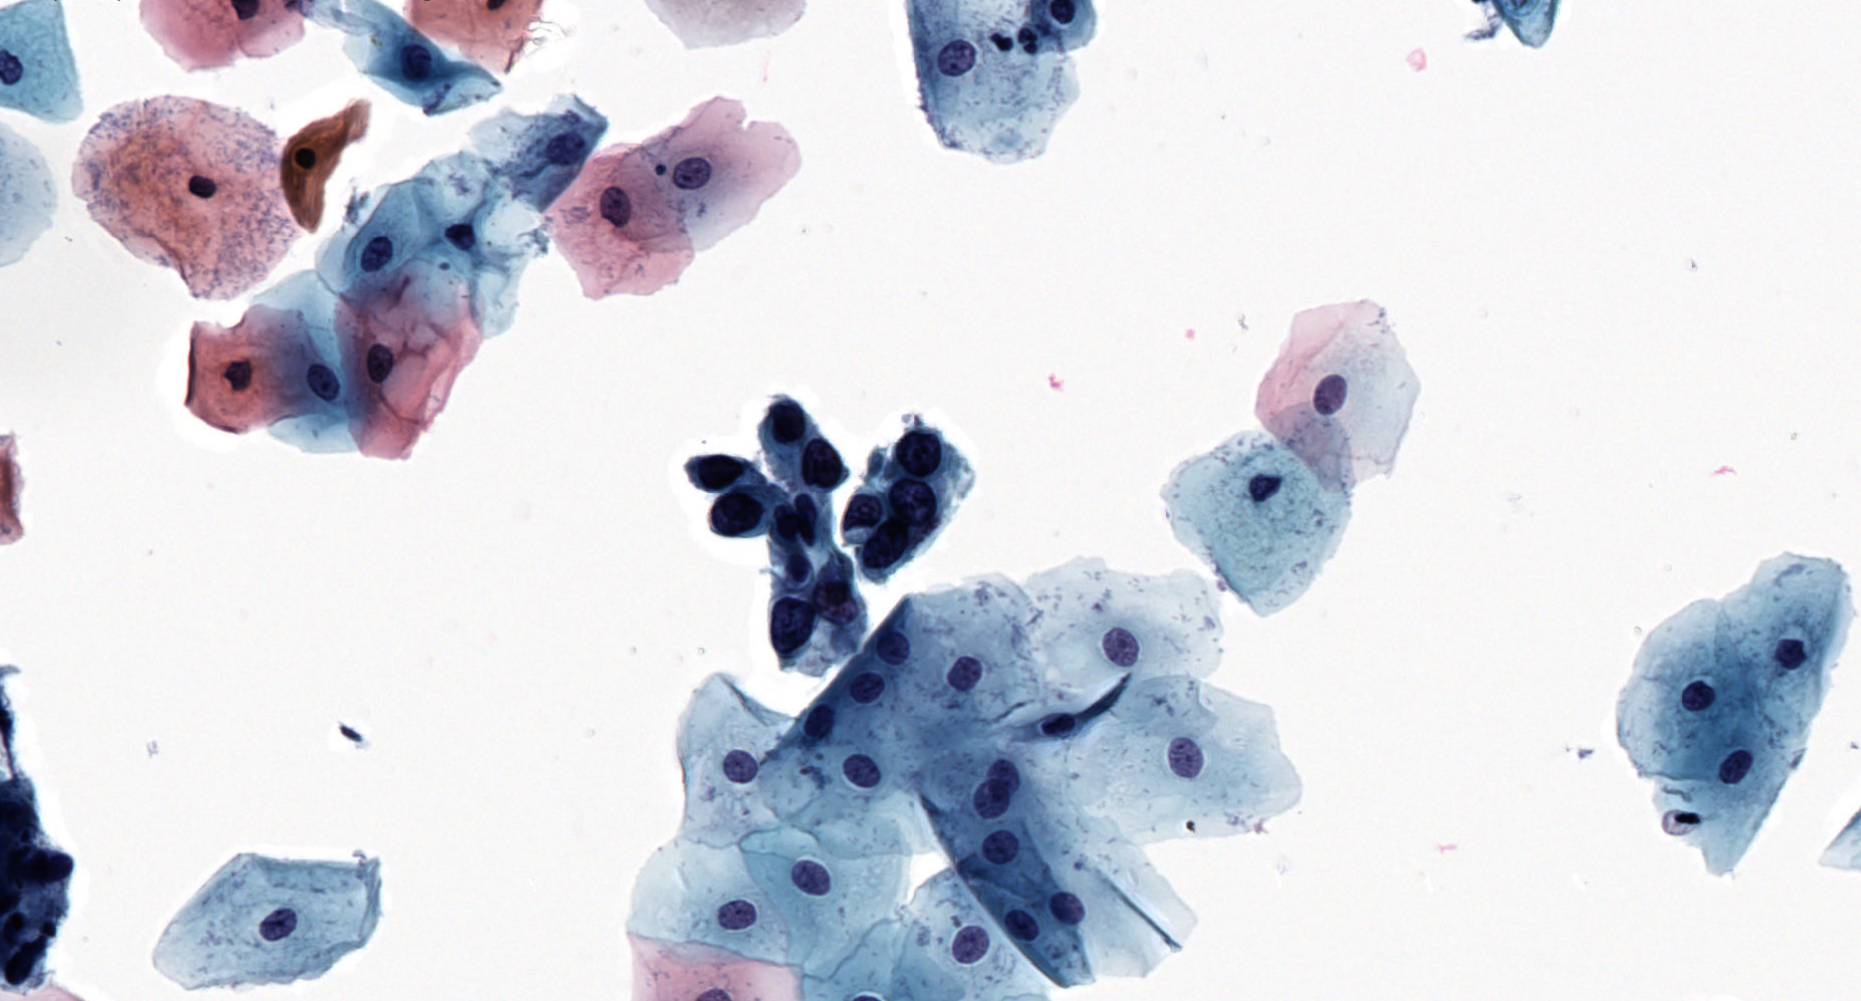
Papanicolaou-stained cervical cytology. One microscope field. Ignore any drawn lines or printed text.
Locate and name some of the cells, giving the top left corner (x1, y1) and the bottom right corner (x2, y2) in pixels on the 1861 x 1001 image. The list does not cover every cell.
- x1=74, y1=57, x2=381, y2=308: superficial squamous cell(s)
- x1=656, y1=359, x2=994, y2=690: HSIL